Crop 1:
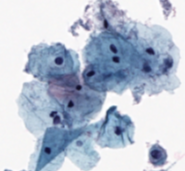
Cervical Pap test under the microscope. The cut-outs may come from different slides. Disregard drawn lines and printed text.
Gardnerella vaginalis (shift in flora suggestive of bacterial vaginosis).
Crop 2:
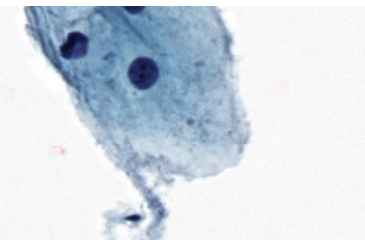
Read as intermediate squamous cell(s).
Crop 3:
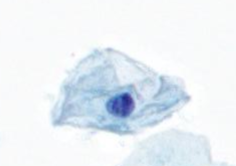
Interpretation: intermediate squamous cell(s).
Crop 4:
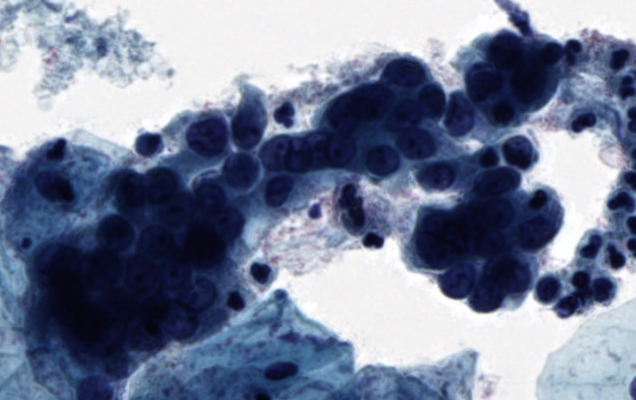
Squamous metaplasia.
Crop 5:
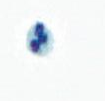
Interpretation: polymorphonuclear neutrophil(s).